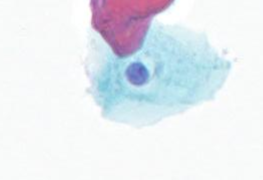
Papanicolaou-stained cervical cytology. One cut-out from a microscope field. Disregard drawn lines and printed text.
Finding: squamous cell(s) with a perinuclear halo